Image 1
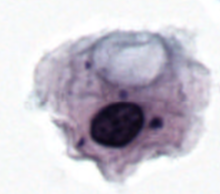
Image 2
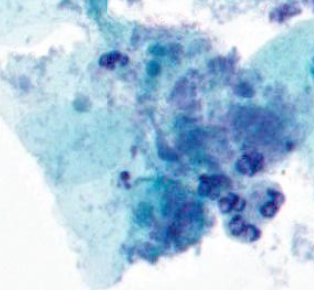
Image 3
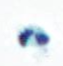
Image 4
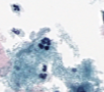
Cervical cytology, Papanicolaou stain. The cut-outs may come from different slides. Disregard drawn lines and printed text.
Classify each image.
Image 1: low-grade squamous intraepithelial lesion (LSIL)
Image 2: Gardnerella vaginalis
Image 3: polymorphonuclear neutrophil(s)
Image 4: polymorphonuclear neutrophil(s)